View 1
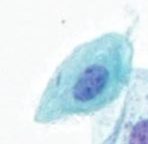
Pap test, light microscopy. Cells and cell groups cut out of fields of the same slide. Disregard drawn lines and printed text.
Finding: squamous metaplasia
Category: non-neoplastic finding
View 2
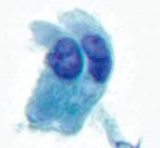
Finding: atypical endocervical cells, favor neoplastic
Category: epithelial cell abnormality, glandular
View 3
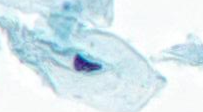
Finding: superficial squamous cell(s)
Category: normal cellular component
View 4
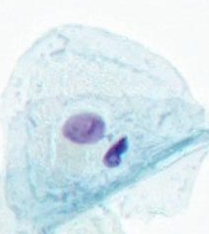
Finding: intermediate squamous cell(s)
Category: normal cellular component